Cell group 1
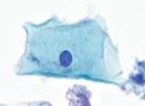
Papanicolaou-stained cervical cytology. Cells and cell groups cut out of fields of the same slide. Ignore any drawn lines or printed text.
Seen here: intermediate squamous cell(s) (category: normal cellular component).
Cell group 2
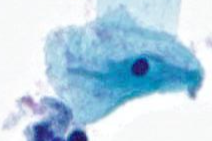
Intermediate squamous cell(s). Category: normal cellular component.
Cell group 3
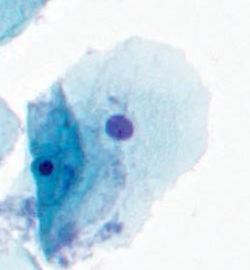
The finding here is intermediate squamous cell(s).
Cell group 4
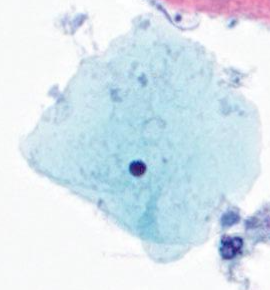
Superficial squamous cell(s). Category: normal cellular component.
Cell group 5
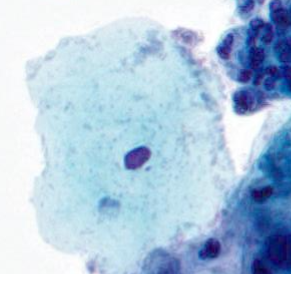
Superficial squamous cell(s).